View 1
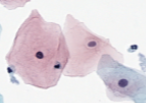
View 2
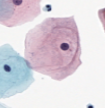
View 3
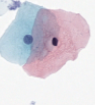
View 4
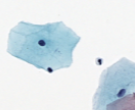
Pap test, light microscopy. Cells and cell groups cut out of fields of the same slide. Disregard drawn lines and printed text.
View 1: superficial squamous cell(s)
View 2: superficial squamous cell(s)
View 3: superficial squamous cell(s)
View 4: superficial squamous cell(s)